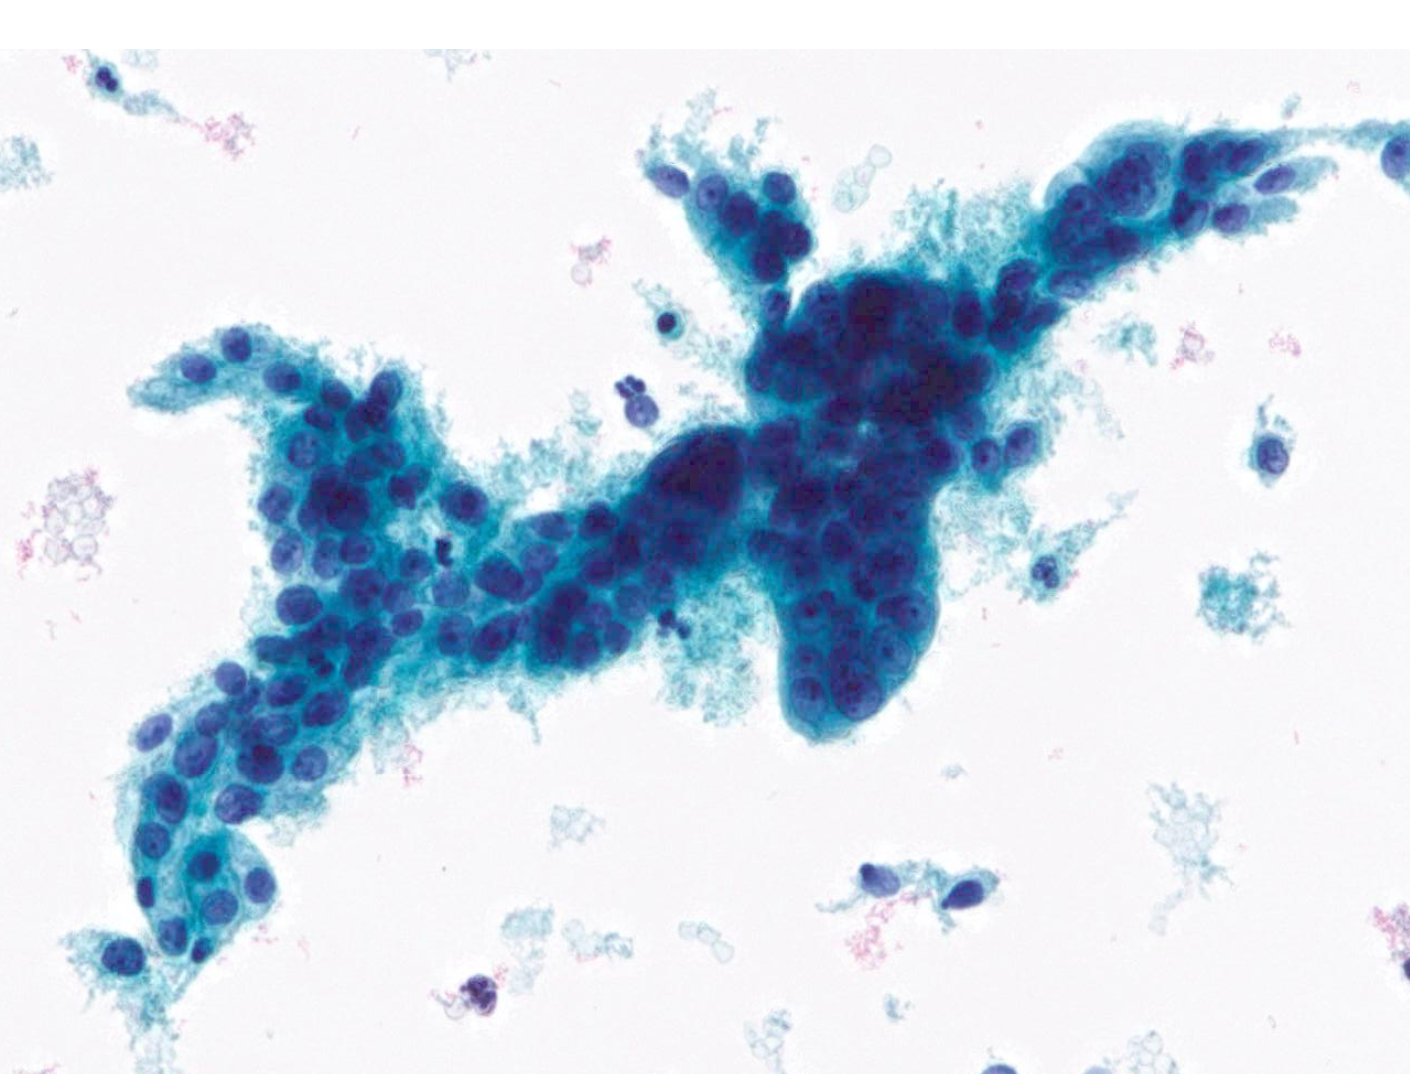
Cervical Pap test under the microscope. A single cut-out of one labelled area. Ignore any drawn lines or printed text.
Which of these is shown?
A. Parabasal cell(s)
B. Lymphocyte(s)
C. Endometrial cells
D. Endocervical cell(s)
D. Endocervical cell(s)